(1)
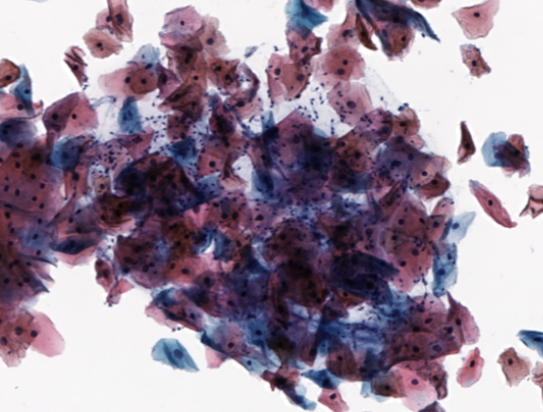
Cervical cytology, Papanicolaou stain.
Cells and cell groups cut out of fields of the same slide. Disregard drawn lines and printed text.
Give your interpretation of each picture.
Fungal organisms morphologically consistent with Candida spp.
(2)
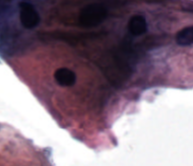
Interpretation: superficial squamous cell(s).
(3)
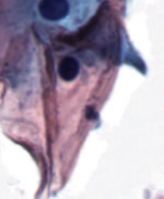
This shows superficial squamous cell(s).
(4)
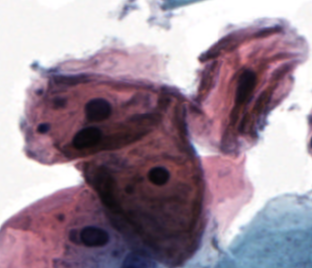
Superficial squamous cell(s).
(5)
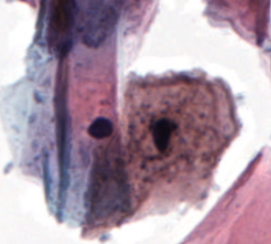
The finding here is superficial squamous cell(s).
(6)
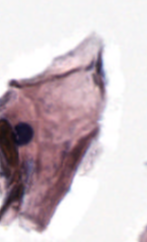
This shows superficial squamous cell(s).